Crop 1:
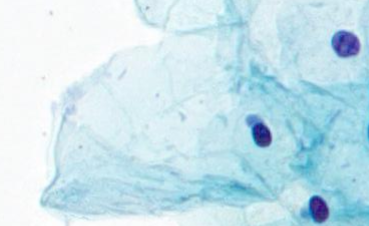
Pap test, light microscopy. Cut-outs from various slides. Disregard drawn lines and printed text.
This shows superficial squamous cell(s).
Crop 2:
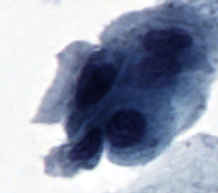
High-grade squamous intraepithelial lesion (HSIL).
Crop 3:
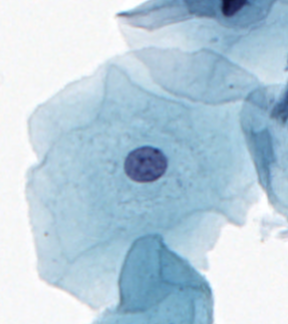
The finding here is intermediate squamous cell(s).